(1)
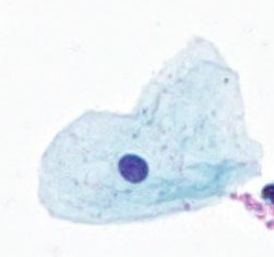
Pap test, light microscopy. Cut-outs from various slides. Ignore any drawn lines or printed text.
Interpretation: intermediate squamous cell(s).
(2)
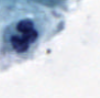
Neutrophil(s).
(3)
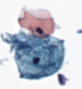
Interpretation: superficial squamous cell(s).